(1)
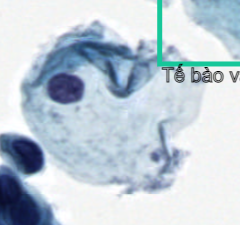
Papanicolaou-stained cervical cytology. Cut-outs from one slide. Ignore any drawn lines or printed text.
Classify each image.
The finding here is intermediate squamous cell(s).
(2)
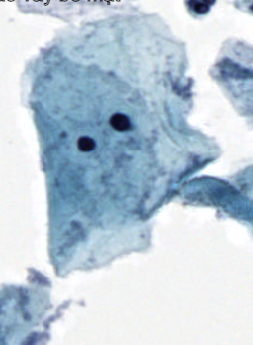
Seen here: superficial squamous cell(s) (category: normal cellular component).
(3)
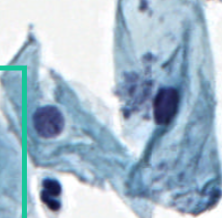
Intermediate squamous cell(s). Category: normal cellular component.
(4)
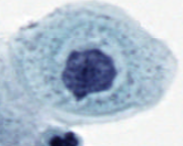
This shows LSIL.
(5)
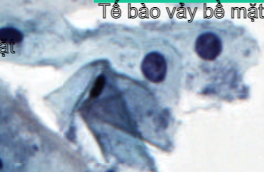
Seen here: intermediate squamous cell(s) (category: normal cellular component).